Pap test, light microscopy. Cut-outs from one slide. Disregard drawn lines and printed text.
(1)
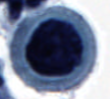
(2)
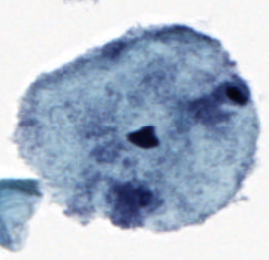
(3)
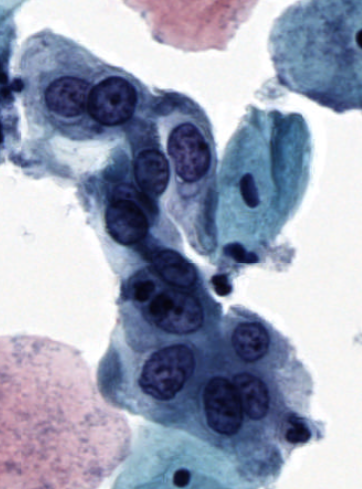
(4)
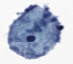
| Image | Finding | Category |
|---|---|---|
| 1 | ASC-H | epithelial cell abnormality, squamous |
| 2 | Gardnerella vaginalis | organism |
| 3 | squamous cell(s) with repair | non-neoplastic finding |
| 4 | Gardnerella vaginalis | organism |